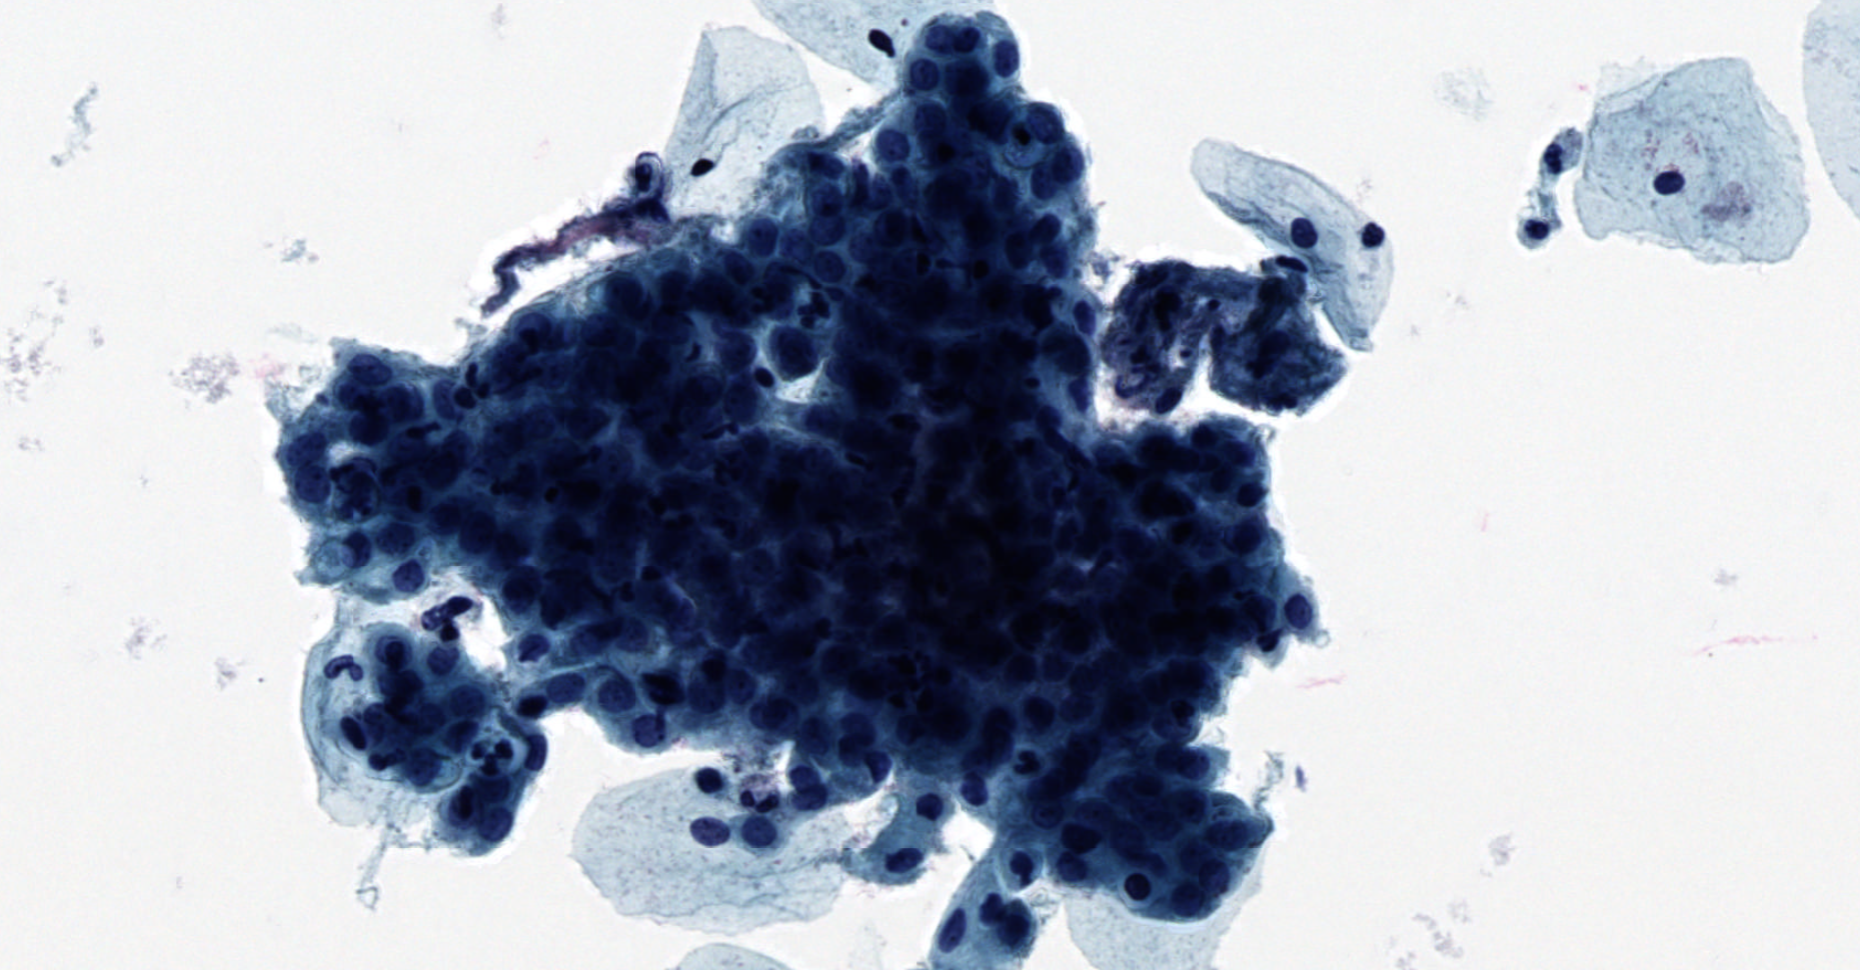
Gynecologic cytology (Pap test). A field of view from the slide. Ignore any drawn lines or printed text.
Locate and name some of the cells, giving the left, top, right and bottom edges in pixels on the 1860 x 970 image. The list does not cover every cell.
1. Superficial squamous cell(s): left=1523, top=56, right=1840, bottom=305